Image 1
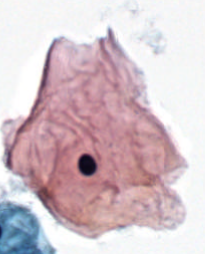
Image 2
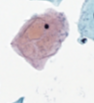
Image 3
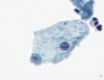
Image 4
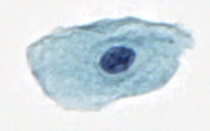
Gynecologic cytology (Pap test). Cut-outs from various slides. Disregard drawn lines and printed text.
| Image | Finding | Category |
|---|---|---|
| 1 | superficial squamous cell(s) | normal cellular component |
| 2 | superficial squamous cell(s) | normal cellular component |
| 3 | intermediate squamous cell(s) | normal cellular component |
| 4 | intermediate squamous cell(s) | normal cellular component |